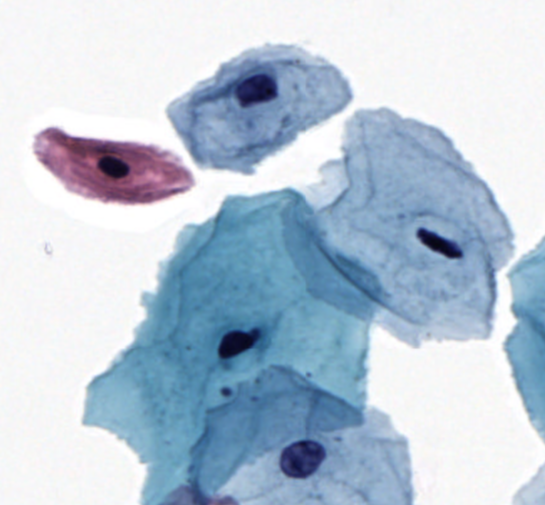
Papanicolaou-stained cervical cytology.
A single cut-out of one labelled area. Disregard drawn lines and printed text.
{"finding": "superficial squamous cell(s)", "category": "normal cellular component"}